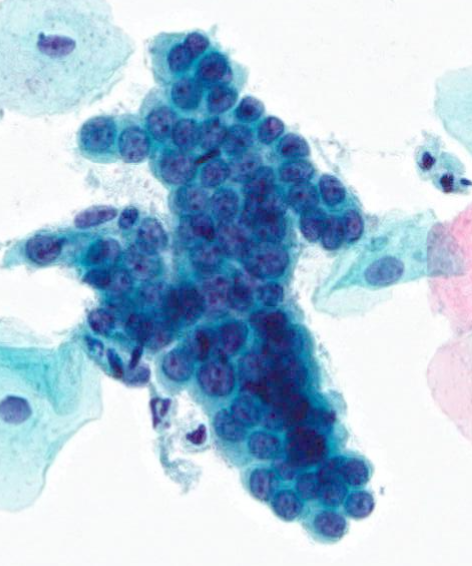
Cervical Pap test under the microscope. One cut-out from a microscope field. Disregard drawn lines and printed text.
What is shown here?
The finding here is endocervical glandular cell(s).